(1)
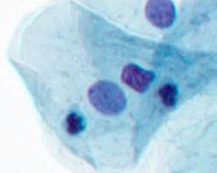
Cervical Pap test under the microscope.
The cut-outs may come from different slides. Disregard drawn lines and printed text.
Intermediate squamous cell(s).
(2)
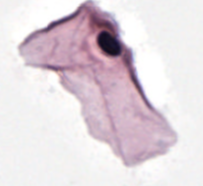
The finding here is superficial squamous cell(s).
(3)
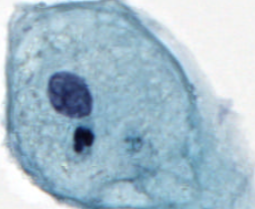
Read as intermediate squamous cell(s).
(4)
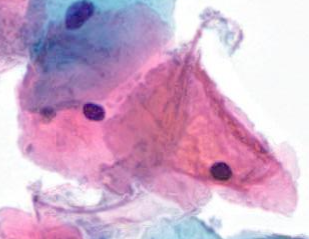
Seen here: superficial squamous cell(s) (category: normal cellular component).
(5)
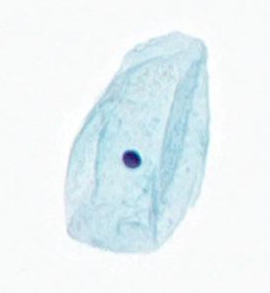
The finding here is superficial squamous cell(s).